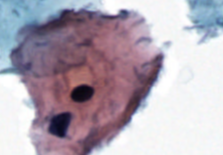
Pap test, light microscopy.
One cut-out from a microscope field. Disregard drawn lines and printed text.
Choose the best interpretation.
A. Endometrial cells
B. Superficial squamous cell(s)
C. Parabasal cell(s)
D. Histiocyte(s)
B. Superficial squamous cell(s)